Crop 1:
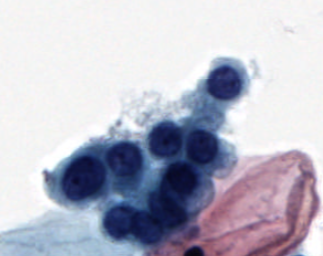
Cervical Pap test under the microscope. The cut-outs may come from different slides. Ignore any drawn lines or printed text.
Finding: squamous metaplasia
Category: non-neoplastic finding
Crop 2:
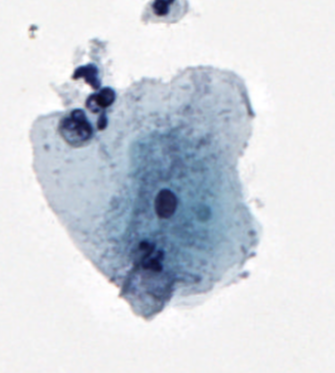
Finding: superficial squamous cell(s)
Category: normal cellular component
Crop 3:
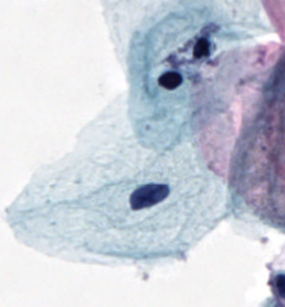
Finding: intermediate squamous cell(s)
Category: normal cellular component
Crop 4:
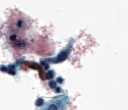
Finding: HSIL
Category: epithelial cell abnormality, squamous
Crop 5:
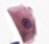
Finding: keratotic change
Category: non-neoplastic finding
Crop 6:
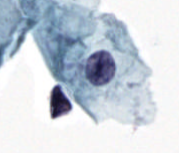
Finding: intermediate squamous cell(s)
Category: normal cellular component